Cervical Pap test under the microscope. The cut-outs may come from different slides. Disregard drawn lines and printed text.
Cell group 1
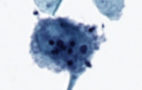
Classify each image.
Seen here: shift in flora suggestive of bacterial vaginosis (category: organism).
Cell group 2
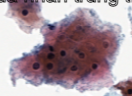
Read as shift in flora suggestive of bacterial vaginosis.
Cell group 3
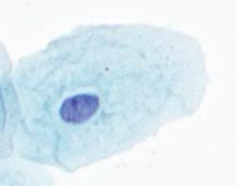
Seen here: intermediate squamous cell(s) (category: normal cellular component).
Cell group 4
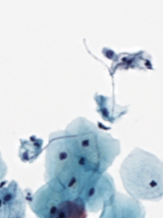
Candida spp. Category: organism.
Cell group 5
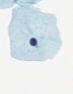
Read as intermediate squamous cell(s).
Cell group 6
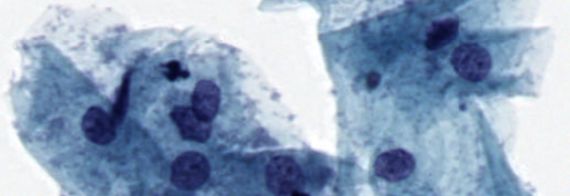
Intermediate squamous cell(s).
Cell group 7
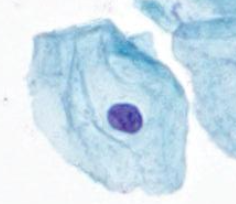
Read as intermediate squamous cell(s).
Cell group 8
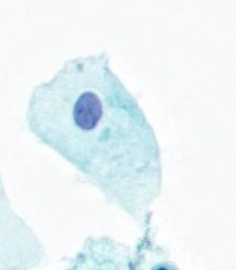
Interpretation: intermediate squamous cell(s).